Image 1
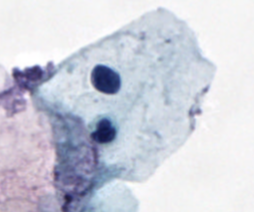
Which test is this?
Cervical Pap test under the microscope.
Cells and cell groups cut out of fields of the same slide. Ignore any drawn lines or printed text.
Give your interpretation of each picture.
Read as intermediate squamous cell(s).
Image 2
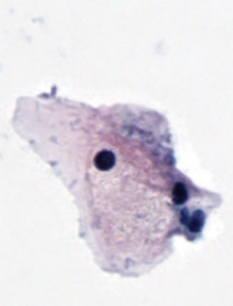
Interpretation: superficial squamous cell(s).
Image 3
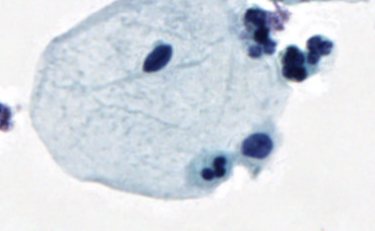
Superficial squamous cell(s).
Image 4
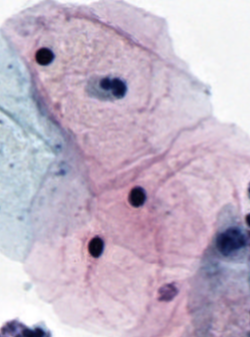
Seen here: superficial squamous cell(s) (category: normal cellular component).